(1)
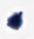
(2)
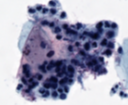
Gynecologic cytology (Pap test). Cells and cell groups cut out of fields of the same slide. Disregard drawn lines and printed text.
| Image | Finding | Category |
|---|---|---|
| 1 | ASC-H | epithelial cell abnormality, squamous |
| 2 | Gardnerella vaginalis (shift in flora suggestive of bacterial vaginosis) | organism |